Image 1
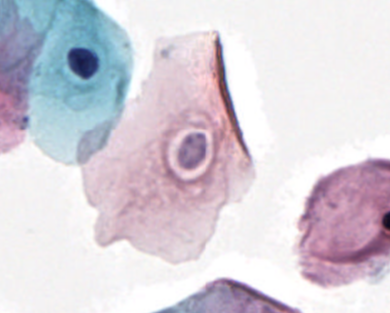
Papanicolaou-stained cervical cytology.
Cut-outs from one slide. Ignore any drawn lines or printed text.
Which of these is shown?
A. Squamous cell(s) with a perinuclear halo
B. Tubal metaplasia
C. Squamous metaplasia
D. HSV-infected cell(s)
A. Squamous cell(s) with a perinuclear halo
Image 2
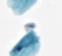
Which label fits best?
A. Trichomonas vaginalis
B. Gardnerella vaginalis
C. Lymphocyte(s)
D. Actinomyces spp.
A. Trichomonas vaginalis